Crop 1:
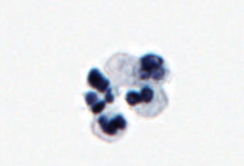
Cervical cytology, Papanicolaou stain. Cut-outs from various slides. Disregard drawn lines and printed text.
This shows polymorphonuclear neutrophil(s).
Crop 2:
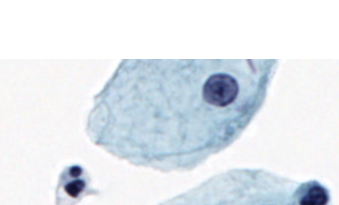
Interpretation: intermediate squamous cell(s).
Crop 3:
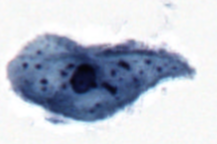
The finding here is superficial squamous cell(s).
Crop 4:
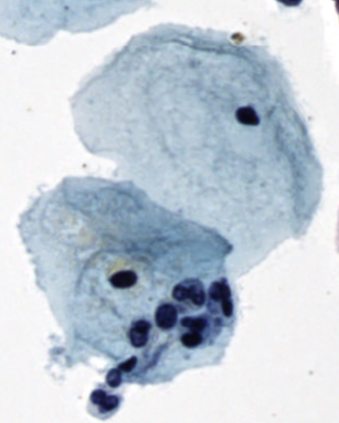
Superficial squamous cell(s). Category: normal cellular component.
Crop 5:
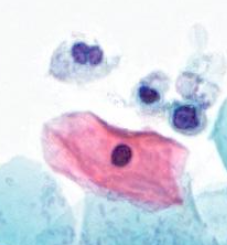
Superficial squamous cell(s). Category: normal cellular component.